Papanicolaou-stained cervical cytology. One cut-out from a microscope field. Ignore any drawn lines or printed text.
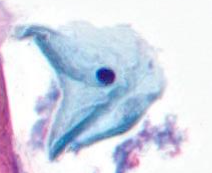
Finding: superficial squamous cell(s)
Category: normal cellular component